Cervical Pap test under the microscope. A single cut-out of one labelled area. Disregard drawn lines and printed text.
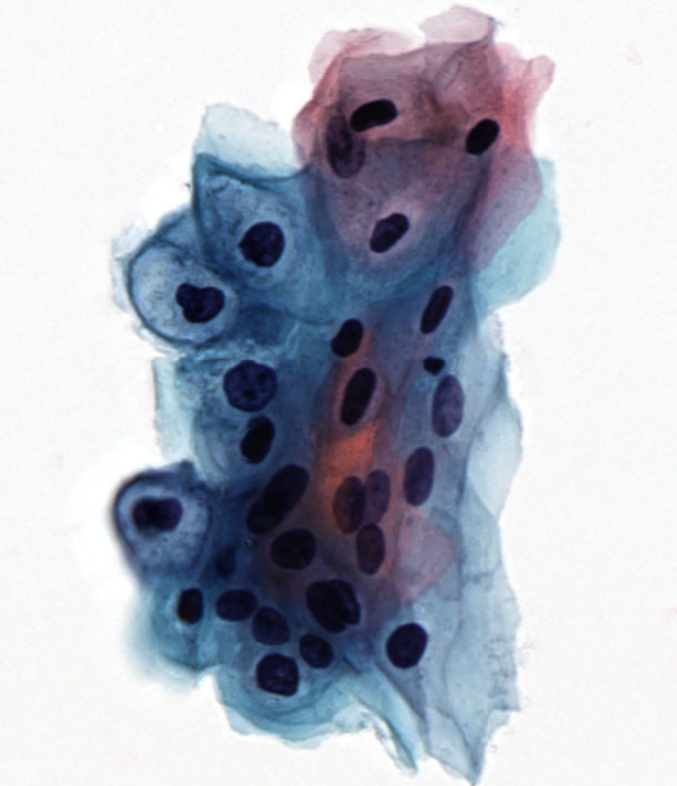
{"finding": "LSIL", "category": "epithelial cell abnormality, squamous"}